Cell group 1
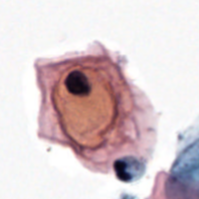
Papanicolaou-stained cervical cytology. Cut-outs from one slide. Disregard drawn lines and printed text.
{"finding": "superficial squamous cell(s)", "category": "normal cellular component"}
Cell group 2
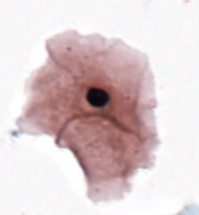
{"finding": "superficial squamous cell(s)", "category": "normal cellular component"}
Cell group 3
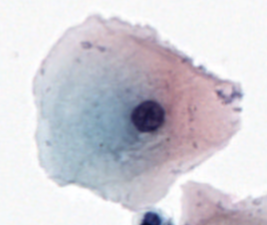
{"finding": "superficial squamous cell(s)", "category": "normal cellular component"}
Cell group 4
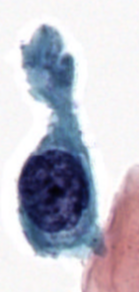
{"finding": "HSIL", "category": "epithelial cell abnormality, squamous"}
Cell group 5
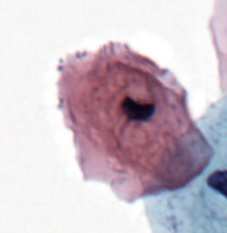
{"finding": "superficial squamous cell(s)", "category": "normal cellular component"}
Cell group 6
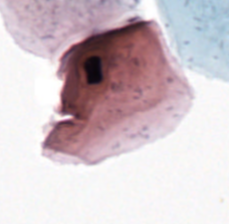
{"finding": "superficial squamous cell(s)", "category": "normal cellular component"}